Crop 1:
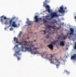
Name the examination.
Cervical Pap test under the microscope.
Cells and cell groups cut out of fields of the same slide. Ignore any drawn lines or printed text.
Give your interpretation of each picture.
The finding here is superficial squamous cell(s).
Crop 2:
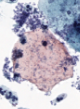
Superficial squamous cell(s). Category: normal cellular component.
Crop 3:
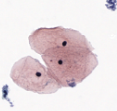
Superficial squamous cell(s).
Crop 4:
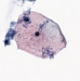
Superficial squamous cell(s). Category: normal cellular component.
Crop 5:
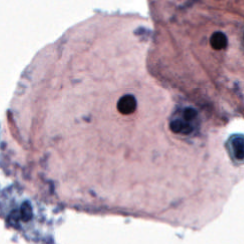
This shows superficial squamous cell(s).